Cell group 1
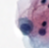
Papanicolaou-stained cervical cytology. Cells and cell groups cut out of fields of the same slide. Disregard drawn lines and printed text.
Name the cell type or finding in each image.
Interpretation: squamous metaplasia.
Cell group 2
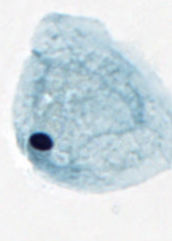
The finding here is superficial squamous cell(s).
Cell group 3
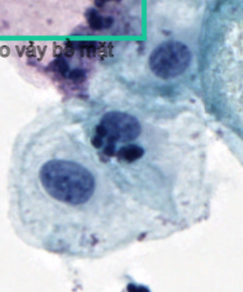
Interpretation: parabasal cell(s).
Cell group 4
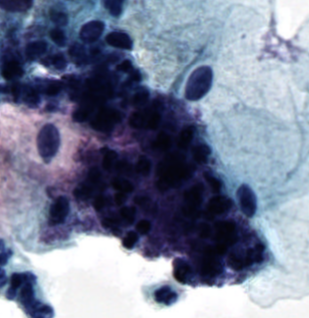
Endocervical glandular cell(s). Category: normal cellular component.
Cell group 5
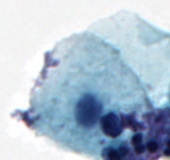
Parabasal cell(s). Category: normal cellular component.
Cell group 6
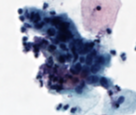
Interpretation: endocervical glandular cell(s).
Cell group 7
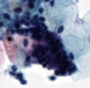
Endocervical glandular cell(s). Category: normal cellular component.
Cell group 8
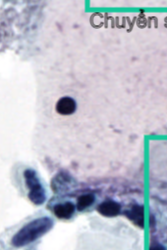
Interpretation: superficial squamous cell(s).